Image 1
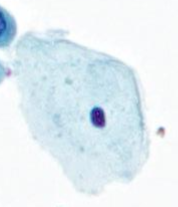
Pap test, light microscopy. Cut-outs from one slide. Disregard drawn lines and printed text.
The finding here is superficial squamous cell(s).
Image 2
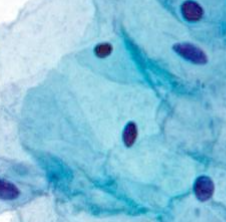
Seen here: superficial squamous cell(s) (category: normal cellular component).
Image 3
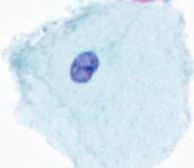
Intermediate squamous cell(s).
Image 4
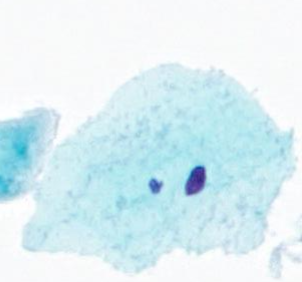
Interpretation: superficial squamous cell(s).
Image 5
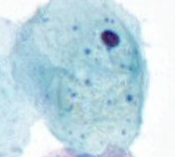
Seen here: superficial squamous cell(s) (category: normal cellular component).
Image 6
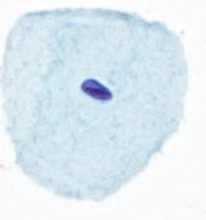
This shows superficial squamous cell(s).
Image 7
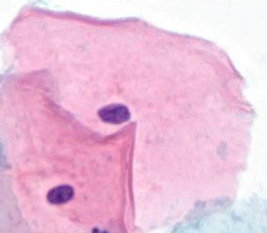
Read as superficial squamous cell(s).
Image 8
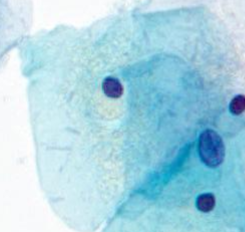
This shows superficial squamous cell(s).